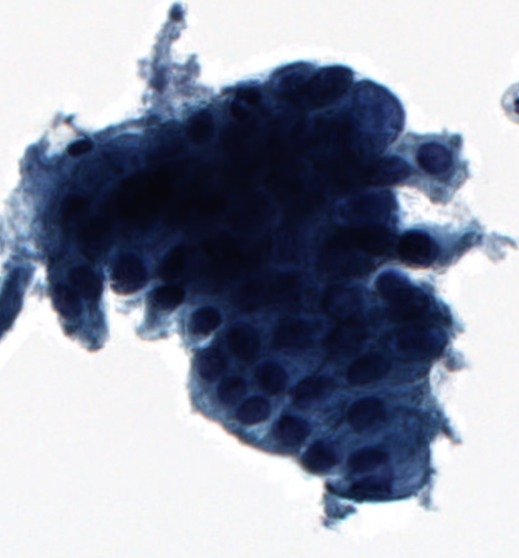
Gynecologic cytology (Pap test).
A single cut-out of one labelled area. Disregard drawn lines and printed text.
Endocervical cell(s). Category: normal cellular component.